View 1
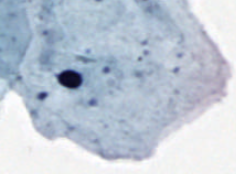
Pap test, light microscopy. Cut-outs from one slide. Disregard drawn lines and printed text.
Seen here: superficial squamous cell(s) (category: normal cellular component).
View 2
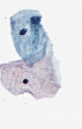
Seen here: superficial squamous cell(s) (category: normal cellular component).
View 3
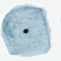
This shows superficial squamous cell(s).
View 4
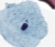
Seen here: superficial squamous cell(s) (category: normal cellular component).
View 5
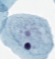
Read as superficial squamous cell(s).